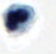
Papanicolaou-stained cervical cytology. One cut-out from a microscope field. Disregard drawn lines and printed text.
The finding here is neutrophil(s).